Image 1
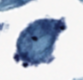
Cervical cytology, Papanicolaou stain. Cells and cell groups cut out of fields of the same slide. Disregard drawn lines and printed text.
{"finding": "Gardnerella vaginalis", "category": "organism"}
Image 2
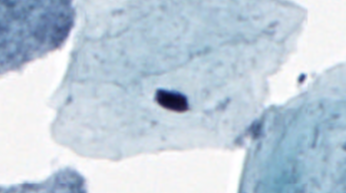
{"finding": "superficial squamous cell(s)", "category": "normal cellular component"}